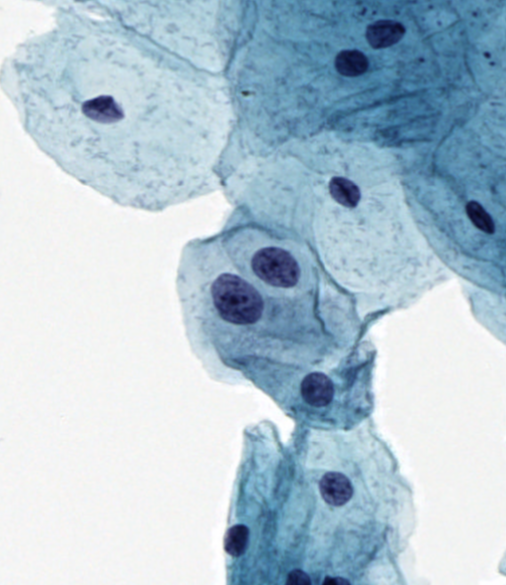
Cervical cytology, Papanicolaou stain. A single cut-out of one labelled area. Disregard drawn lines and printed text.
{"finding": "intermediate squamous cell(s)", "category": "normal cellular component"}